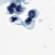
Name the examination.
Cervical cytology, Papanicolaou stain.
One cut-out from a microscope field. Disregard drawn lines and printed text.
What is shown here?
Polymorphonuclear neutrophil(s).